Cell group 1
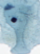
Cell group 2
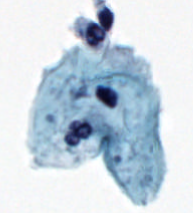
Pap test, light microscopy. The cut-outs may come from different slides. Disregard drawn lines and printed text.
Cell group 1: superficial squamous cell(s)
Cell group 2: superficial squamous cell(s)